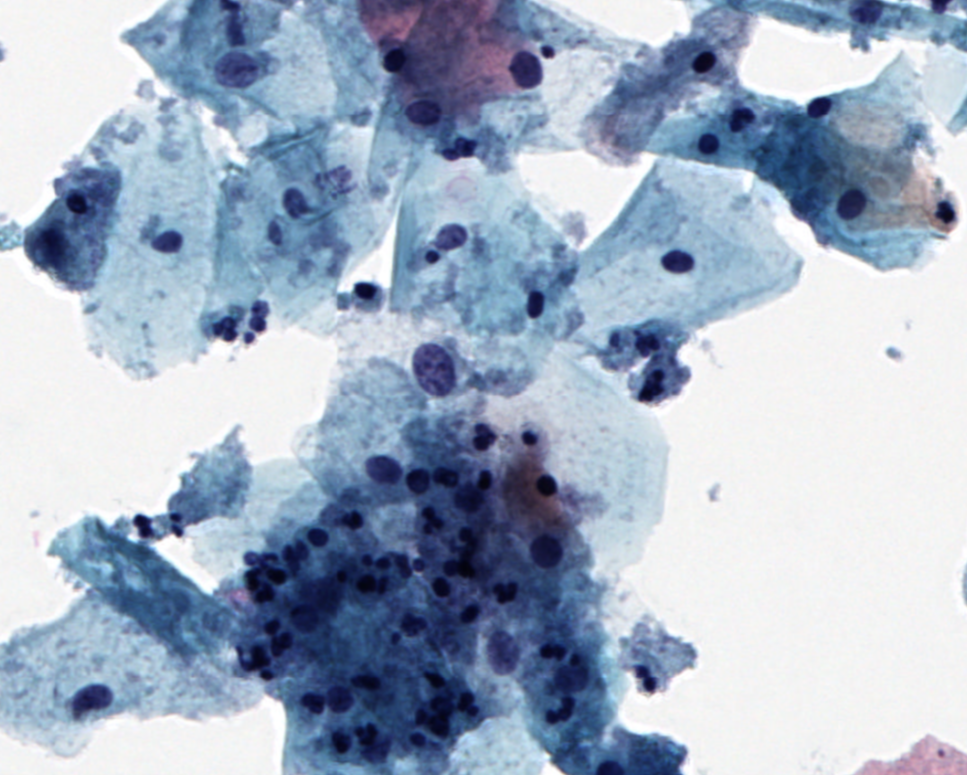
Gynecologic cytology (Pap test).
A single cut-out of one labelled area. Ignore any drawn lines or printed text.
Gardnerella vaginalis. Category: organism.